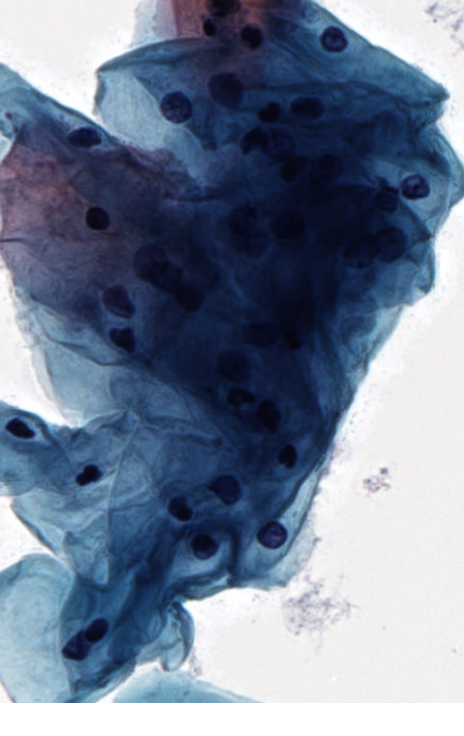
Pap test, light microscopy.
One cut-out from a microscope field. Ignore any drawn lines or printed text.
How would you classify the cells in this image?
Intermediate squamous cell(s). Category: normal cellular component.